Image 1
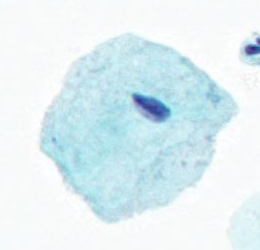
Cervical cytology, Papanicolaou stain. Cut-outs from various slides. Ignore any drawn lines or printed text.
Read as intermediate squamous cell(s).
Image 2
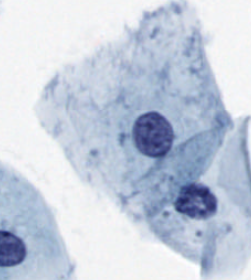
Intermediate squamous cell(s).
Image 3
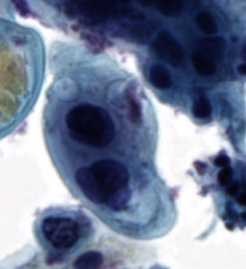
HSIL. Category: epithelial cell abnormality, squamous.
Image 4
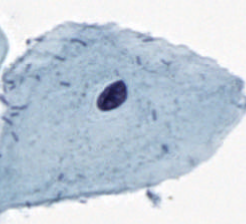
The finding here is superficial squamous cell(s).
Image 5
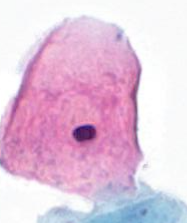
Seen here: superficial squamous cell(s) (category: normal cellular component).